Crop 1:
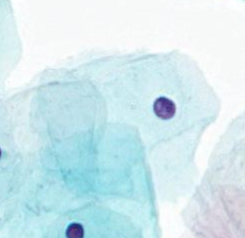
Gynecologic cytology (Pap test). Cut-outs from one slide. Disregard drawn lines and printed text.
Seen here: superficial squamous cell(s) (category: normal cellular component).
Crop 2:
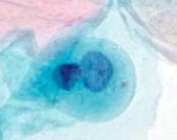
Squamous metaplasia. Category: non-neoplastic finding.
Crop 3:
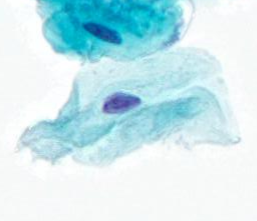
Intermediate squamous cell(s). Category: normal cellular component.
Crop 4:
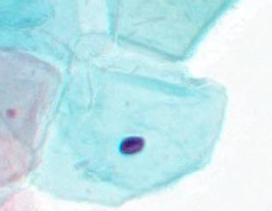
Superficial squamous cell(s). Category: normal cellular component.
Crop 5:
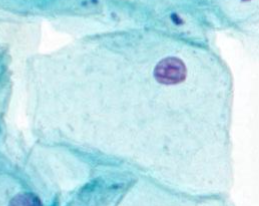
Interpretation: intermediate squamous cell(s).
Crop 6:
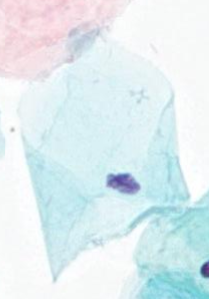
Intermediate squamous cell(s).
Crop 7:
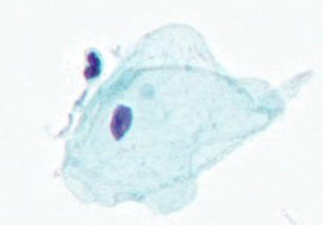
The finding here is intermediate squamous cell(s).
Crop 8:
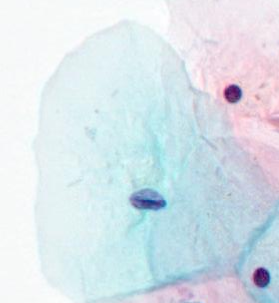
Intermediate squamous cell(s).